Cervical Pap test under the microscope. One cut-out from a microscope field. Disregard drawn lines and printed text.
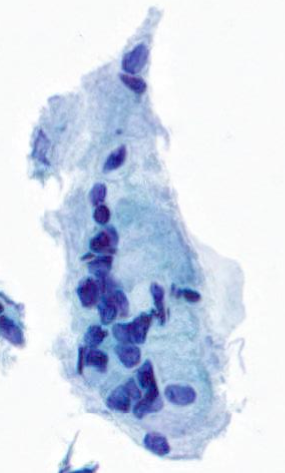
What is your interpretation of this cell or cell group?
Endocervical cell(s).